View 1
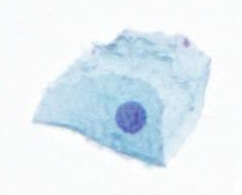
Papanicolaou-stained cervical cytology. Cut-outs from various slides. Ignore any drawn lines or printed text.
Interpretation: intermediate squamous cell(s).
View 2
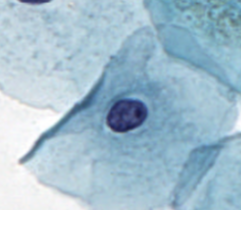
Read as intermediate squamous cell(s).
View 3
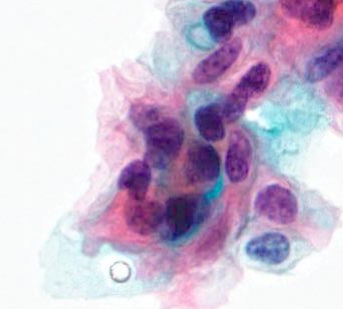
Atypical squamous cells, cannot exclude HSIL (ASC-H). Category: epithelial cell abnormality, squamous.
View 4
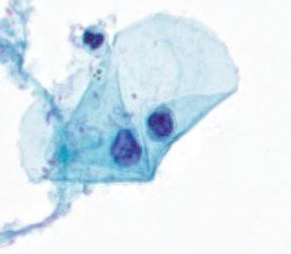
This shows intermediate squamous cell(s).
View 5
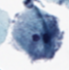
Read as Gardnerella vaginalis.